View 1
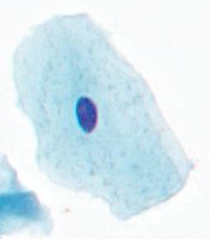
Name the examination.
Cervical cytology, Papanicolaou stain.
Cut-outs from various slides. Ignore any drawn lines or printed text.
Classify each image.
This shows intermediate squamous cell(s).
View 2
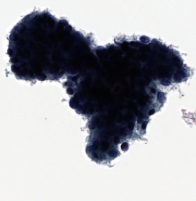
HSIL.
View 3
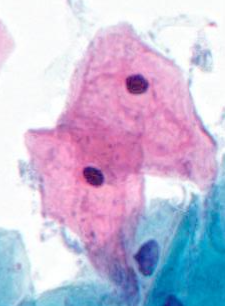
The finding here is superficial squamous cell(s).
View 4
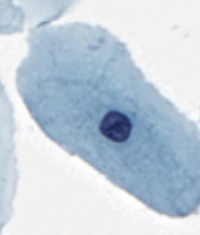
Intermediate squamous cell(s).
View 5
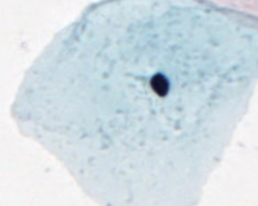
Interpretation: superficial squamous cell(s).